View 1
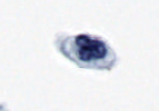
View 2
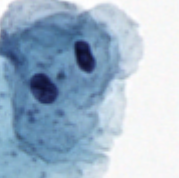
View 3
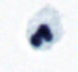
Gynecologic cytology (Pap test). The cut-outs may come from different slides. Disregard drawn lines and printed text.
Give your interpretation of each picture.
View 1: polymorphonuclear neutrophil(s)
View 2: superficial squamous cell(s)
View 3: polymorphonuclear neutrophil(s)